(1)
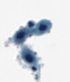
Papanicolaou-stained cervical cytology.
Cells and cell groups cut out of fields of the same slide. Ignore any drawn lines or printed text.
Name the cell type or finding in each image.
Interpretation: basal cell(s).
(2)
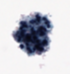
Interpretation: polymorphonuclear neutrophil(s).
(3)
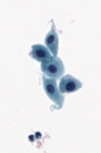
The finding here is squamous metaplasia.
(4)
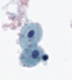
Parabasal cell(s).
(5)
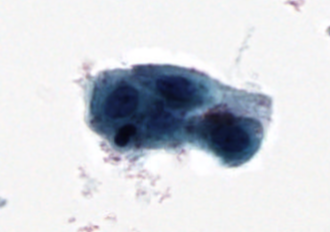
Interpretation: squamous metaplasia.
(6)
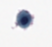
Basal cell(s). Category: normal cellular component.